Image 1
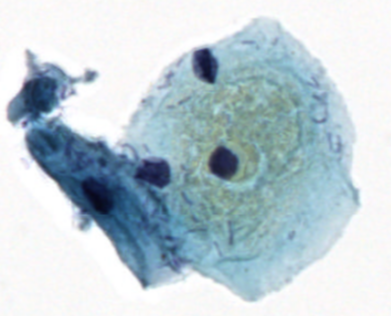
Pap test, light microscopy.
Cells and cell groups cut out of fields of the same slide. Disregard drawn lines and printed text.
Finding: intermediate squamous cell(s)
Category: normal cellular component
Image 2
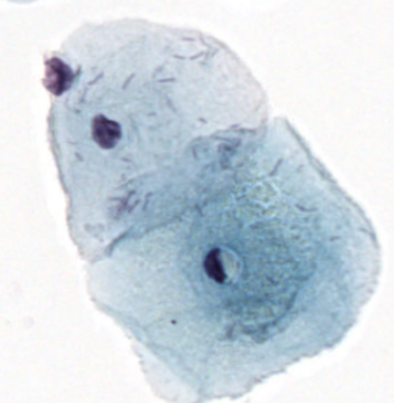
Finding: intermediate squamous cell(s)
Category: normal cellular component
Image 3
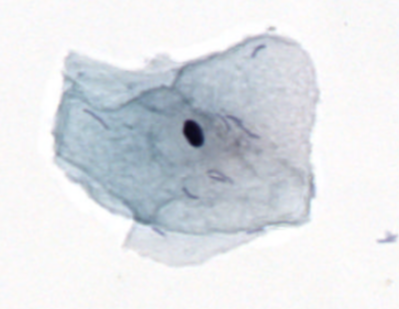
Finding: superficial squamous cell(s)
Category: normal cellular component
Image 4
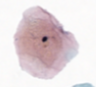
Finding: superficial squamous cell(s)
Category: normal cellular component
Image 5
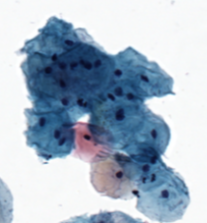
Finding: intermediate squamous cell(s)
Category: normal cellular component